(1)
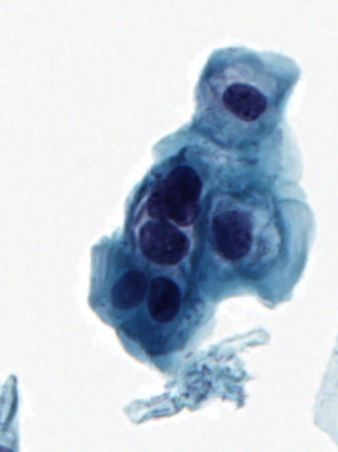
Cervical cytology, Papanicolaou stain.
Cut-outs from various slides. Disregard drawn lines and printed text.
Seen here: LSIL (category: epithelial cell abnormality, squamous).
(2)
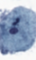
Interpretation: superficial squamous cell(s).
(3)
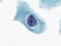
ASC-US.
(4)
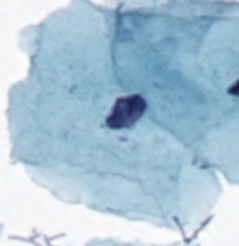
Intermediate squamous cell(s).
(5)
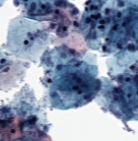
Gardnerella vaginalis (shift in flora suggestive of bacterial vaginosis).
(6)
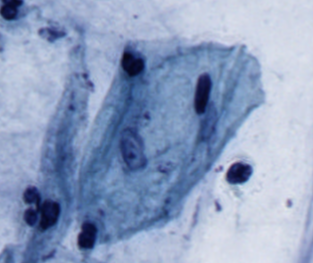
Intermediate squamous cell(s).